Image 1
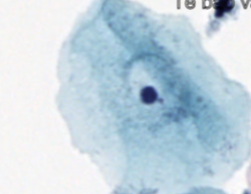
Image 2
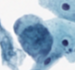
Cervical Pap test under the microscope.
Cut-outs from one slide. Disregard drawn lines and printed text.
Image 1: superficial squamous cell(s)
Image 2: shift in flora suggestive of bacterial vaginosis